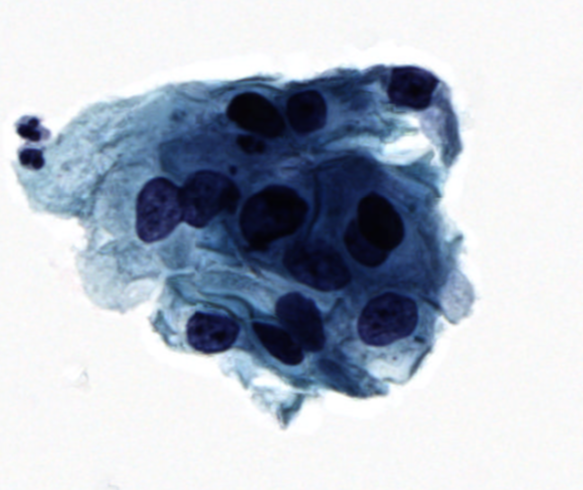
Cervical cytology, Papanicolaou stain.
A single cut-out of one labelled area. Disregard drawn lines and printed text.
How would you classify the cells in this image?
Read as HSIL.